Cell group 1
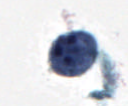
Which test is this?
Pap test, light microscopy.
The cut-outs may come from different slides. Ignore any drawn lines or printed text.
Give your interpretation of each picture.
The finding here is atypical squamous cells, cannot exclude HSIL (ASC-H).
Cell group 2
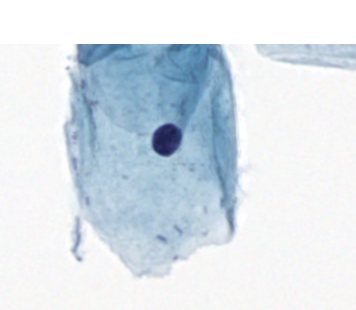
Read as intermediate squamous cell(s).
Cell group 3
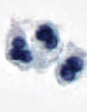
Interpretation: neutrophil(s).